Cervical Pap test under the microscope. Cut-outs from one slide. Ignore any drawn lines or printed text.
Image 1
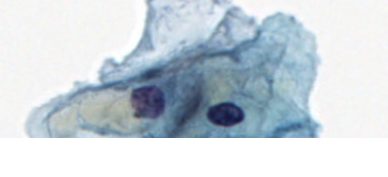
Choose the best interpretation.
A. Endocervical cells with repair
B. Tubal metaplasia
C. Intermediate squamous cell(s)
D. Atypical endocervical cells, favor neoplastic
C. Intermediate squamous cell(s)
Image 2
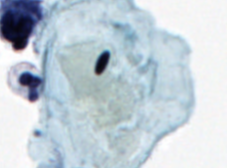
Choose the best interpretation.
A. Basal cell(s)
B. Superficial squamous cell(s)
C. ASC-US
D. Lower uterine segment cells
B. Superficial squamous cell(s)